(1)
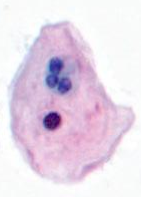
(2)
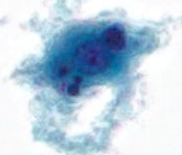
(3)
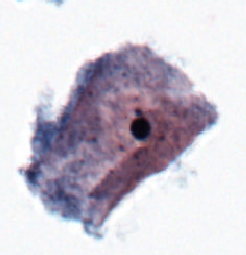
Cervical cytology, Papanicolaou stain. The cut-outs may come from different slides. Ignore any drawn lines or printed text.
Image 1: superficial squamous cell(s)
Image 2: squamous metaplasia
Image 3: Gardnerella vaginalis